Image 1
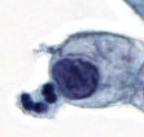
Cervical cytology, Papanicolaou stain.
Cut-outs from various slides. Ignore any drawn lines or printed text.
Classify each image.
Read as low-grade squamous intraepithelial lesion (LSIL).
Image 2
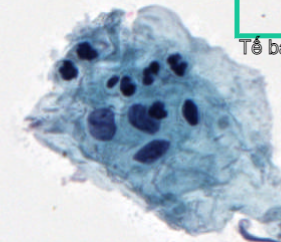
Intermediate squamous cell(s). Category: normal cellular component.